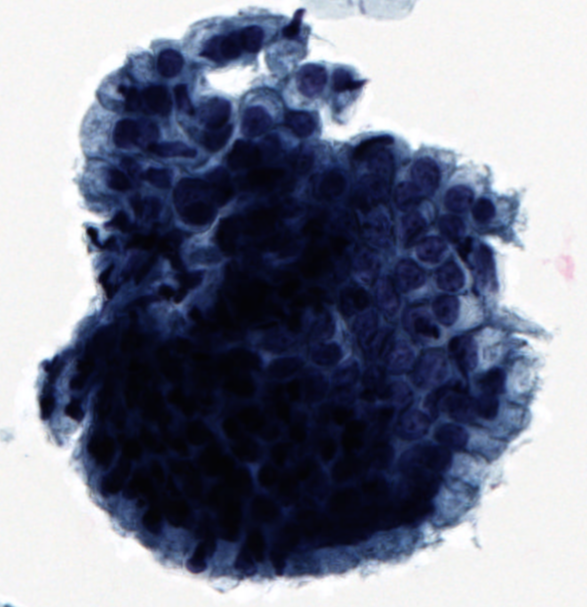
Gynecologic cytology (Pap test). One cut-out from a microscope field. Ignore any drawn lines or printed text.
The finding here is ASC-H.